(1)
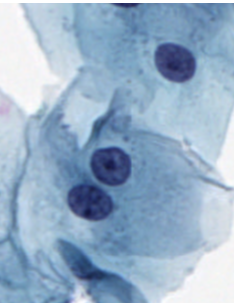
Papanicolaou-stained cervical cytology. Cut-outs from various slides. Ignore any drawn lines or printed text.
Interpretation: intermediate squamous cell(s).
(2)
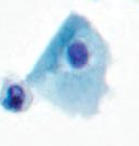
The finding here is superficial squamous cell(s).
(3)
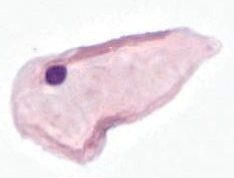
Seen here: superficial squamous cell(s) (category: normal cellular component).
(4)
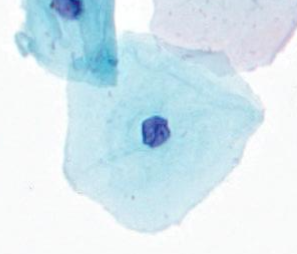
The finding here is intermediate squamous cell(s).
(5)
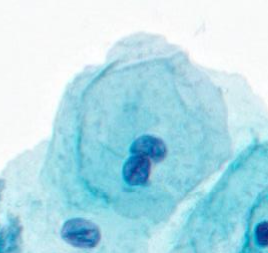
This shows intermediate squamous cell(s).